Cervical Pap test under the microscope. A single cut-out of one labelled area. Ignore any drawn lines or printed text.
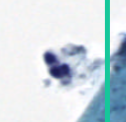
Finding: neutrophil(s)